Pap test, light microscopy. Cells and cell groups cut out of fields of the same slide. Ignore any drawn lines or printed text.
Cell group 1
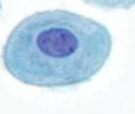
This shows parabasal cell(s).
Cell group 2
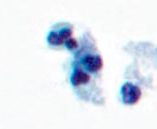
Neutrophil(s).
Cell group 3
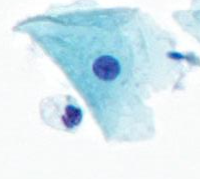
The finding here is intermediate squamous cell(s).
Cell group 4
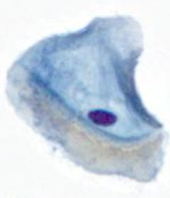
The finding here is intermediate squamous cell(s).
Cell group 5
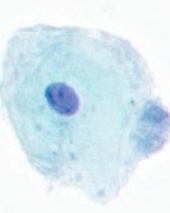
Read as intermediate squamous cell(s).
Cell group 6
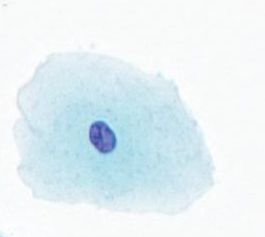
Read as intermediate squamous cell(s).
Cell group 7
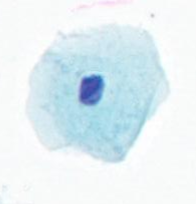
Intermediate squamous cell(s).
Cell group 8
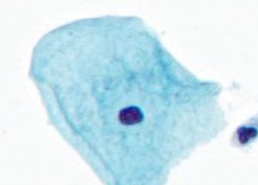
This shows superficial squamous cell(s).